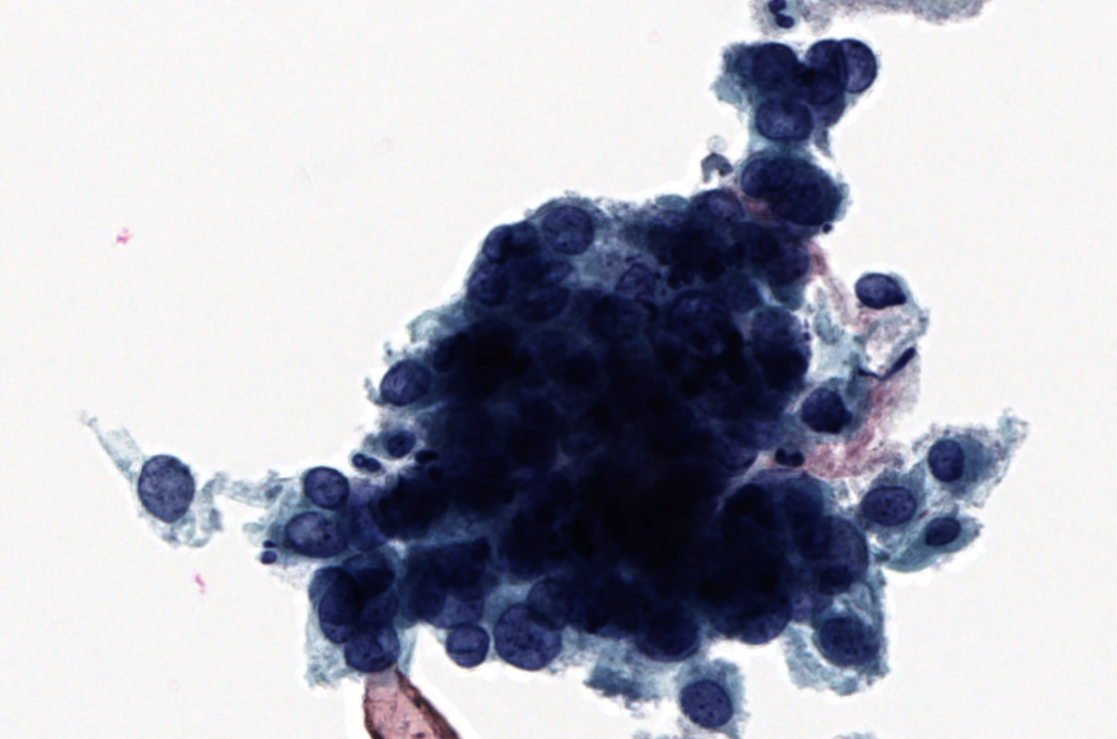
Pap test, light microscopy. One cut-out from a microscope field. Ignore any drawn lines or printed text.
Finding: endometrial cells